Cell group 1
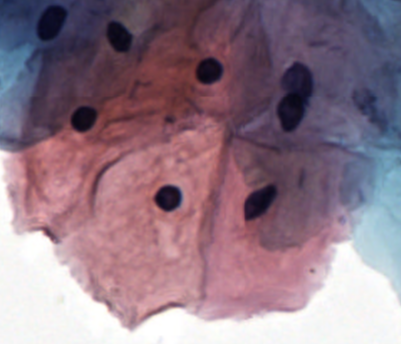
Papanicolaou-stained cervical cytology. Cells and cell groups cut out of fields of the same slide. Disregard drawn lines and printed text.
This shows superficial squamous cell(s).
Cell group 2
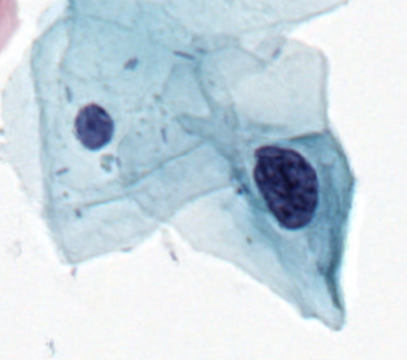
Read as low-grade squamous intraepithelial lesion (LSIL).
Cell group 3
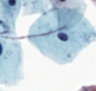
The finding here is Candida spp.
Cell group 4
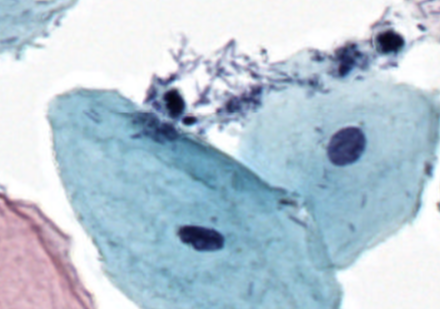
Seen here: intermediate squamous cell(s) (category: normal cellular component).